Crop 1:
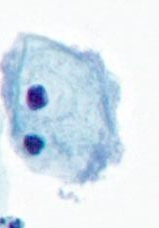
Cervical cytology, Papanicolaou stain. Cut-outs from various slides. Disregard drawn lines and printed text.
Interpretation: superficial squamous cell(s).
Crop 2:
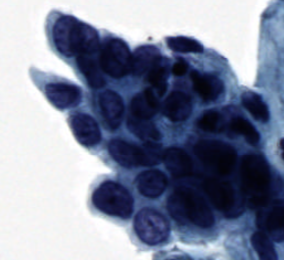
Interpretation: ASC-H.
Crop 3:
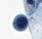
Basal cell(s).
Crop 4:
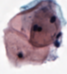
Read as superficial squamous cell(s).
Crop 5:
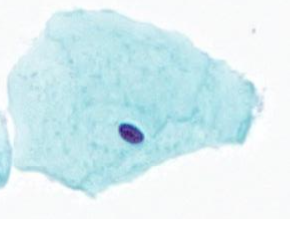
Superficial squamous cell(s).
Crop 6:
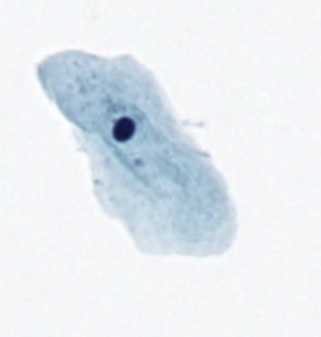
The finding here is superficial squamous cell(s).
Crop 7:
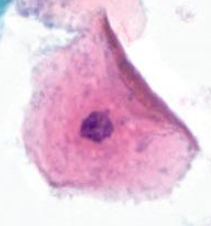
Read as superficial squamous cell(s).
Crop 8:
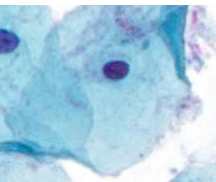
Seen here: superficial squamous cell(s) (category: normal cellular component).